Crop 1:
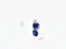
Cervical cytology, Papanicolaou stain.
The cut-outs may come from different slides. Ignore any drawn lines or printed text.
Interpretation: polymorphonuclear neutrophil(s).
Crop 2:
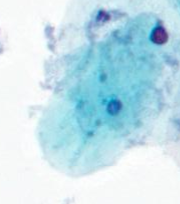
Seen here: superficial squamous cell(s) (category: normal cellular component).
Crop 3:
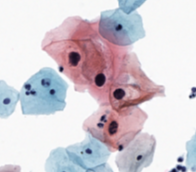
Interpretation: low-grade squamous intraepithelial lesion (LSIL).
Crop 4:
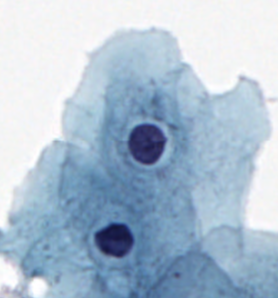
Read as intermediate squamous cell(s).